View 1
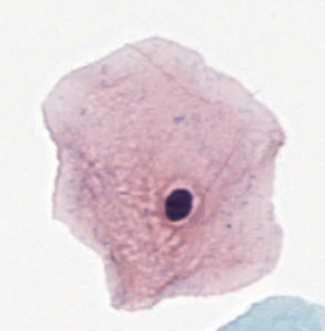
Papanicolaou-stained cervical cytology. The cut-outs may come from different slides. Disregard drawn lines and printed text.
{"finding": "superficial squamous cell(s)", "category": "normal cellular component"}
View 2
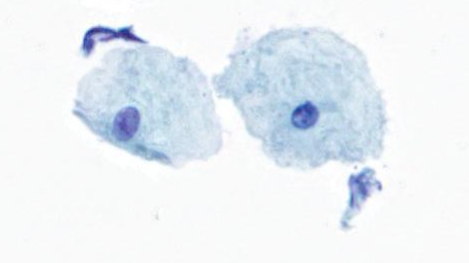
{"finding": "intermediate squamous cell(s)", "category": "normal cellular component"}
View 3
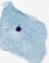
{"finding": "superficial squamous cell(s)", "category": "normal cellular component"}
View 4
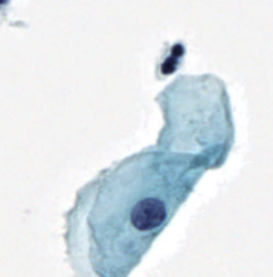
{"finding": "intermediate squamous cell(s)", "category": "normal cellular component"}
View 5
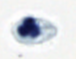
{"finding": "neutrophil(s)"}
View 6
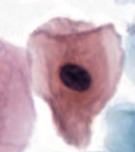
{"finding": "ASC-US", "category": "epithelial cell abnormality, squamous"}